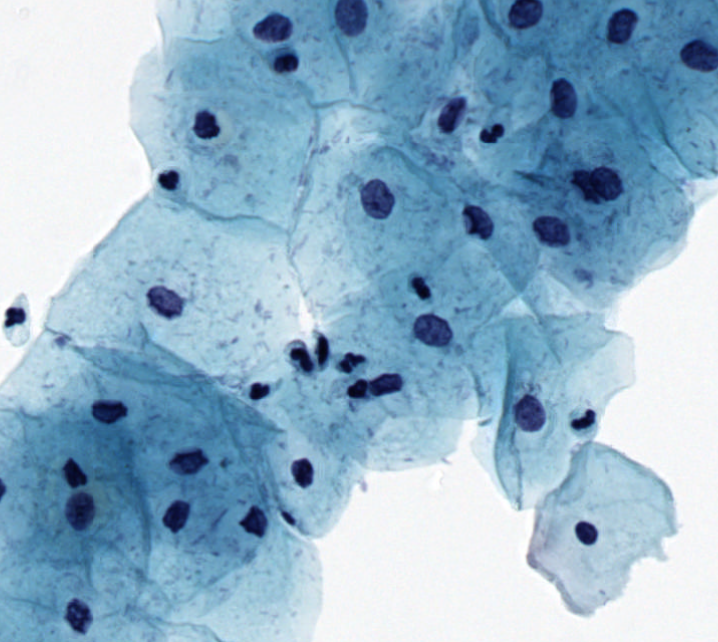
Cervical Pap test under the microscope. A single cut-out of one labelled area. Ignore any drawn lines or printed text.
This shows intermediate squamous cell(s).